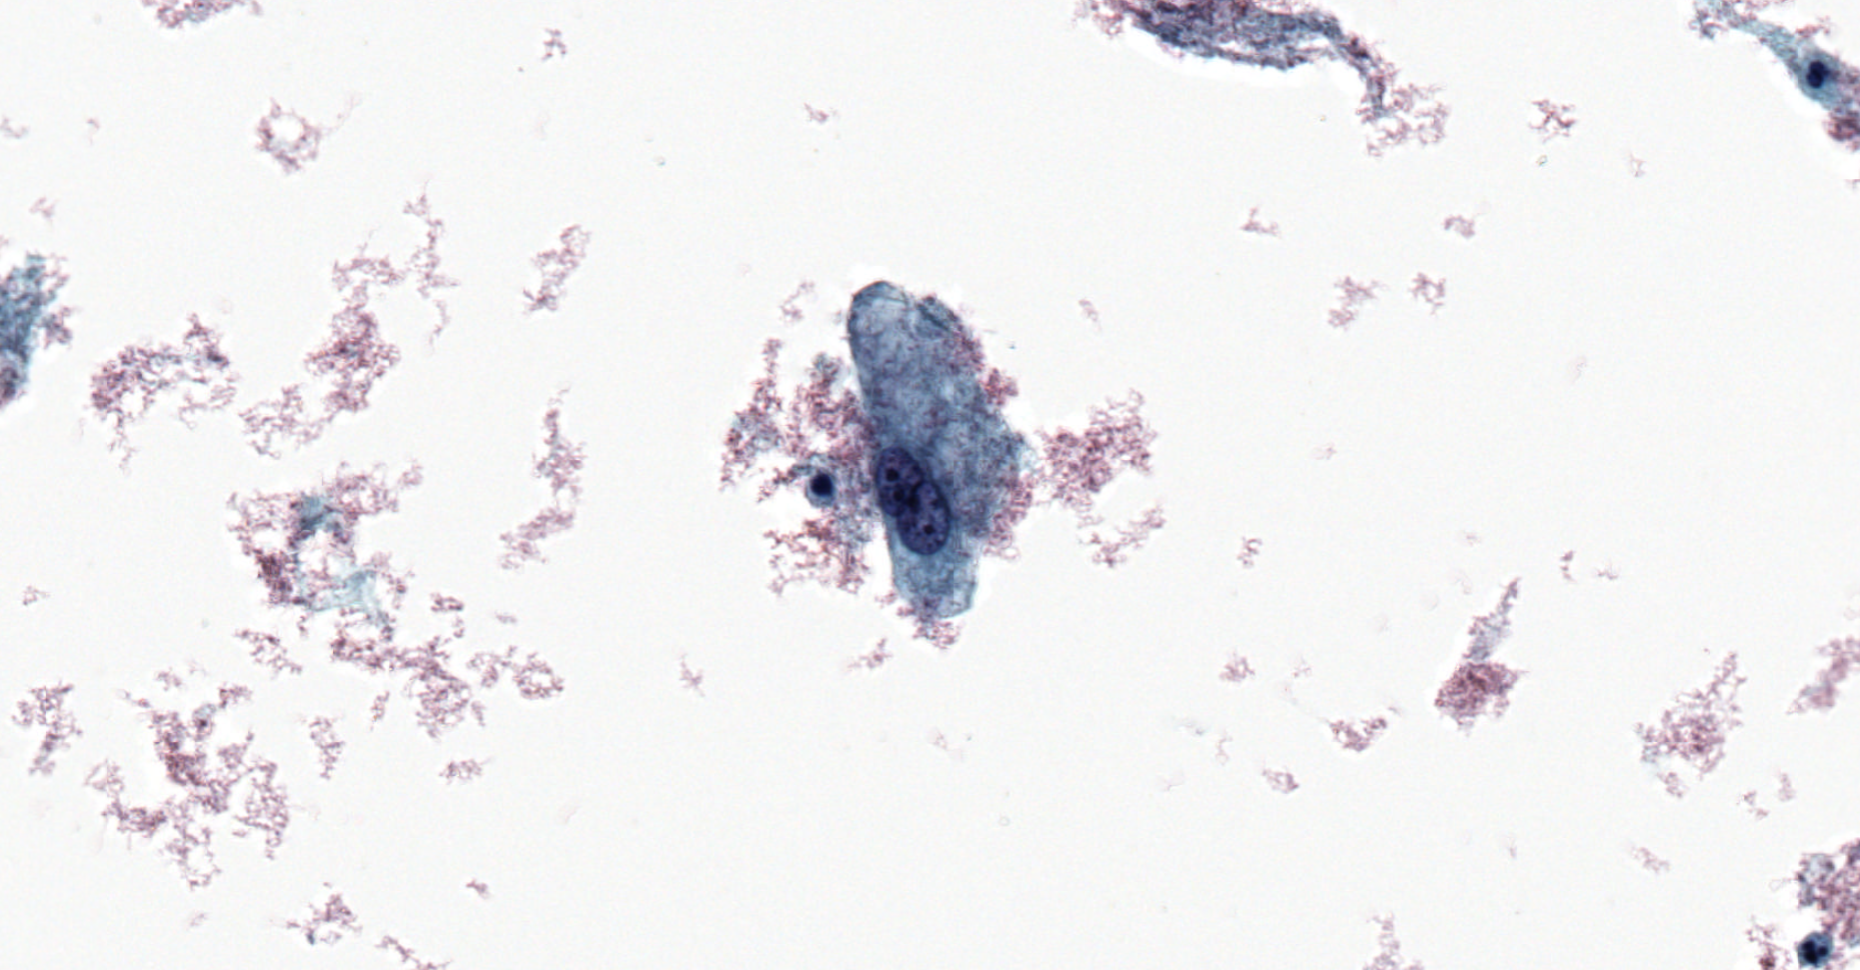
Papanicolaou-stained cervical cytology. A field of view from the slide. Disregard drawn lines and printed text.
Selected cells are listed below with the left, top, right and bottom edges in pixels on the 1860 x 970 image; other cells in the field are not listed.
- left=701, top=224, right=1112, bottom=692: squamous cell(s) with repair